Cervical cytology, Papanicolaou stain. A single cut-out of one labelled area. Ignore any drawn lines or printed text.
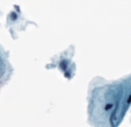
Interpretation: Trichomonas vaginalis.